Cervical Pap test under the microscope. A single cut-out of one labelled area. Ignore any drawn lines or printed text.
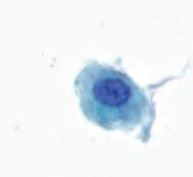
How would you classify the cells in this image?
Interpretation: squamous metaplasia.